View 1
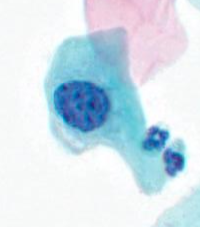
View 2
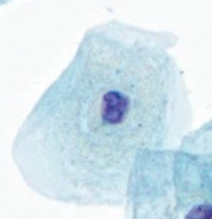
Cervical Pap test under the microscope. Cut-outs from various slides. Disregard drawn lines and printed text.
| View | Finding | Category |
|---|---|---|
| 1 | LSIL | epithelial cell abnormality, squamous |
| 2 | intermediate squamous cell(s) | normal cellular component |